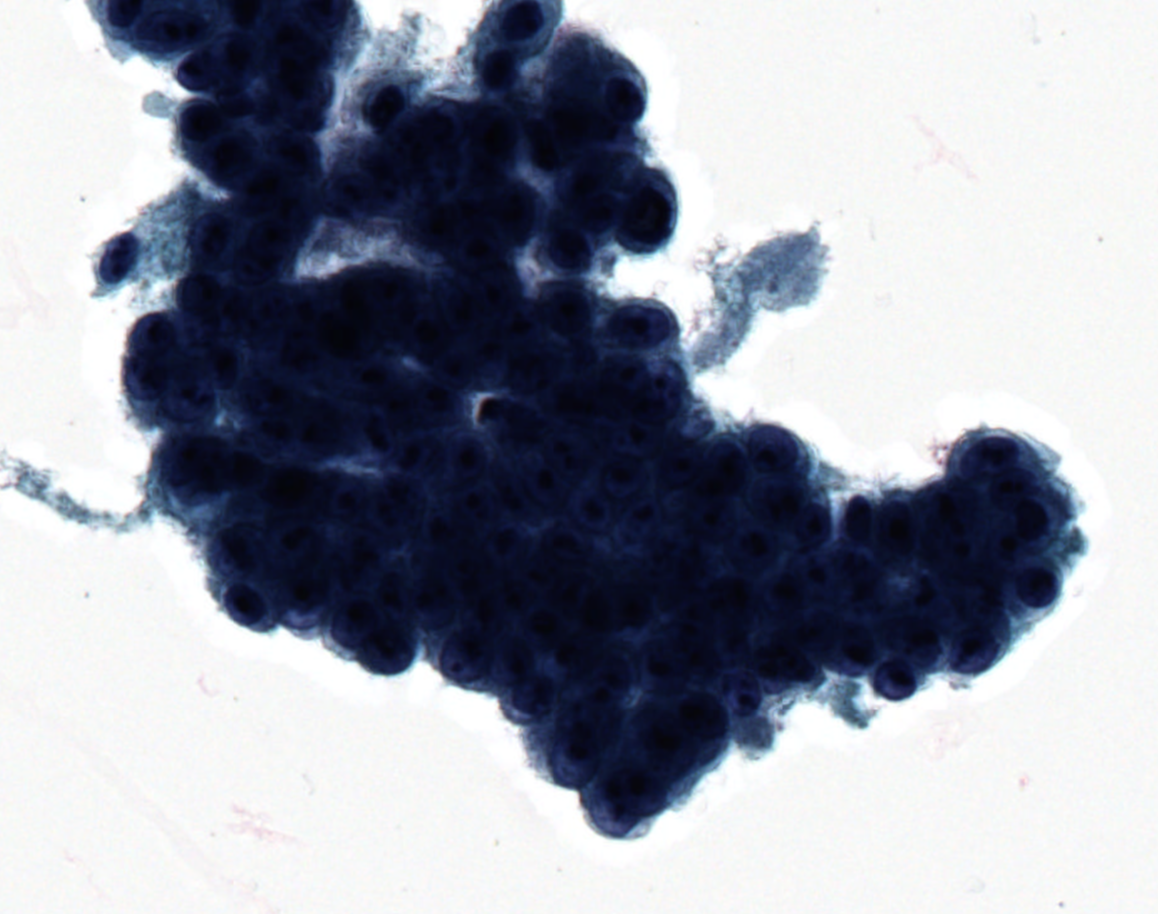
Papanicolaou-stained cervical cytology.
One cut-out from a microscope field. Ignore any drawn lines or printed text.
Endometrial cells.